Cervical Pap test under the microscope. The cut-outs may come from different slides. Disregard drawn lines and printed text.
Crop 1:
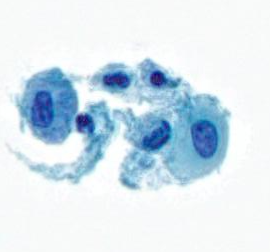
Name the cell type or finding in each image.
Interpretation: parabasal cell(s).
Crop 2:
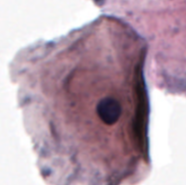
Superficial squamous cell(s). Category: normal cellular component.
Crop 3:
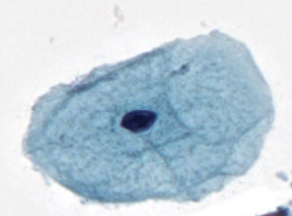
Seen here: superficial squamous cell(s) (category: normal cellular component).
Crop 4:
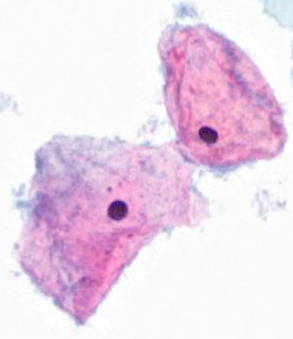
Interpretation: shift in flora suggestive of bacterial vaginosis.